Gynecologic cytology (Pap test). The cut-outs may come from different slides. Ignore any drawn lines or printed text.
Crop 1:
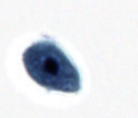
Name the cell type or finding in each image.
The finding here is squamous metaplasia.
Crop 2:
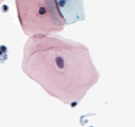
This shows superficial squamous cell(s).
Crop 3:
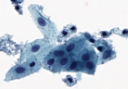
Read as parabasal cell(s).
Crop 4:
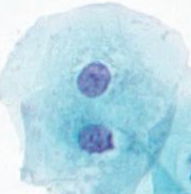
Seen here: intermediate squamous cell(s) (category: normal cellular component).
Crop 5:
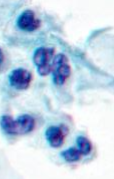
This shows polymorphonuclear neutrophil(s).
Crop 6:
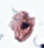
The finding here is ASC-US.